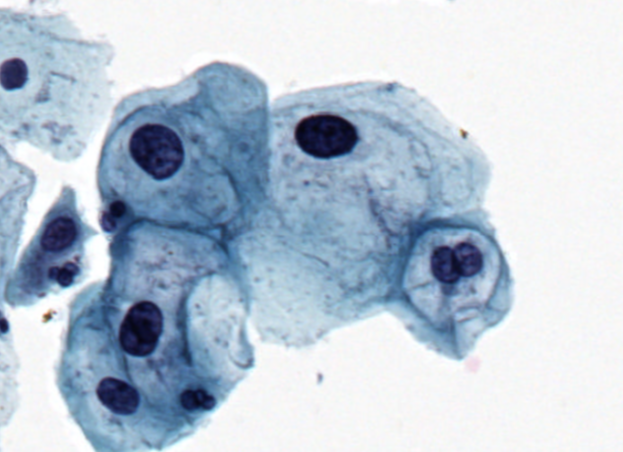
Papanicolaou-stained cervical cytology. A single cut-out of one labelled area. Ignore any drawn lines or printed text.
This shows low-grade squamous intraepithelial lesion (LSIL).